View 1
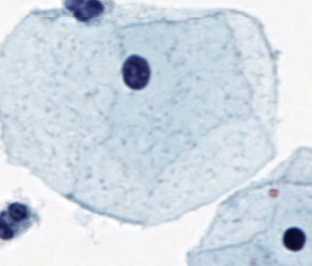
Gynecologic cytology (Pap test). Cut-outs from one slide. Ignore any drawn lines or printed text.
Finding: intermediate squamous cell(s)
Category: normal cellular component
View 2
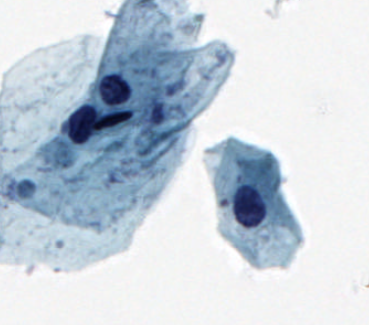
Finding: intermediate squamous cell(s)
Category: normal cellular component
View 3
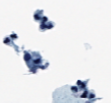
Finding: polymorphonuclear neutrophil(s)